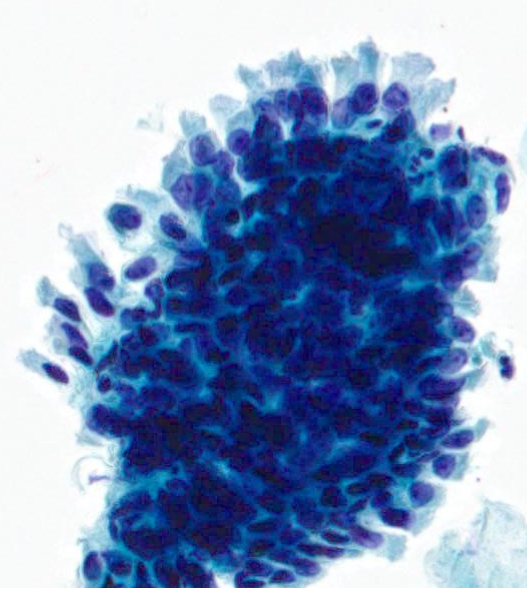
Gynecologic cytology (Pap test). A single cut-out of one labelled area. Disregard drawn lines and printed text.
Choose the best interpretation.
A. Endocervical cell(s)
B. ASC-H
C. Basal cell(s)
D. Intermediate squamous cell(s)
A. Endocervical cell(s)